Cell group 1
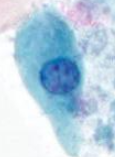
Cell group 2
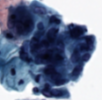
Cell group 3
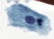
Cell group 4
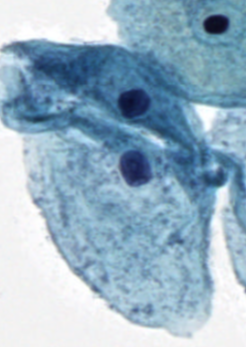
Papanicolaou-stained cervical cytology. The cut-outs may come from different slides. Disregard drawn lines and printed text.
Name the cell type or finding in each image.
Cell group 1: squamous metaplasia
Cell group 2: endocervical glandular cell(s)
Cell group 3: intermediate squamous cell(s)
Cell group 4: intermediate squamous cell(s)